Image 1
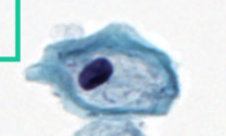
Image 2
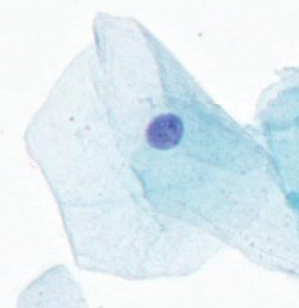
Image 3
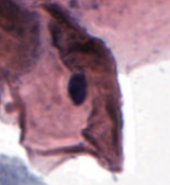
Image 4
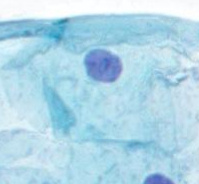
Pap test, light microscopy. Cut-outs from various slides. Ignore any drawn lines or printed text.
Image 1: LSIL
Image 2: intermediate squamous cell(s)
Image 3: superficial squamous cell(s)
Image 4: intermediate squamous cell(s)